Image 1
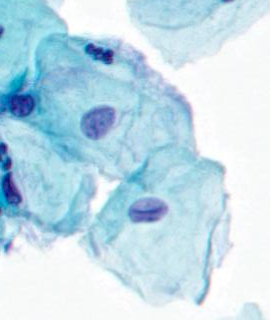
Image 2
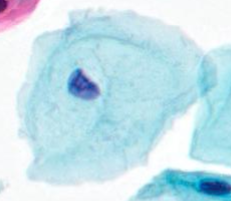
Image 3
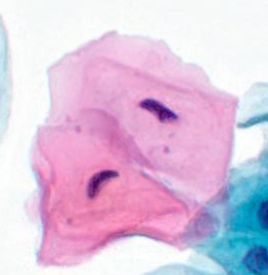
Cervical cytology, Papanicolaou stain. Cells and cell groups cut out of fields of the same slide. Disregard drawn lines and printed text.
Image 1: intermediate squamous cell(s)
Image 2: intermediate squamous cell(s)
Image 3: superficial squamous cell(s)